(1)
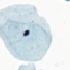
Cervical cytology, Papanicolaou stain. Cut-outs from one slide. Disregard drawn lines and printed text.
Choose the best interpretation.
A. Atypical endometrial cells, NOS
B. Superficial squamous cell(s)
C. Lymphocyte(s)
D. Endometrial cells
B. Superficial squamous cell(s)
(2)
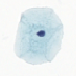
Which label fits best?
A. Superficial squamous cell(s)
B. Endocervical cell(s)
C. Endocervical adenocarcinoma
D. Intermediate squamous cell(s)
D. Intermediate squamous cell(s)
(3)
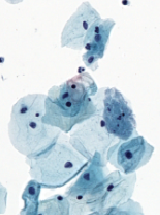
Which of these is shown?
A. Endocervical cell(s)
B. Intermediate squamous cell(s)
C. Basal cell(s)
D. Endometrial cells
B. Intermediate squamous cell(s)